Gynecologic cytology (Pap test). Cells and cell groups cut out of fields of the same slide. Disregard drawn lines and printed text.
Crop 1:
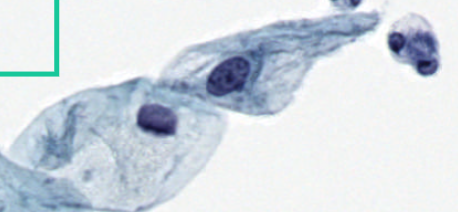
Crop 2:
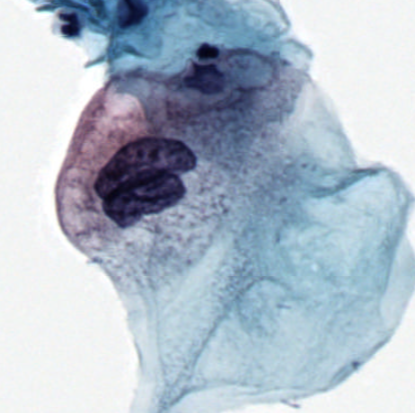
Crop 1: intermediate squamous cell(s)
Crop 2: LSIL